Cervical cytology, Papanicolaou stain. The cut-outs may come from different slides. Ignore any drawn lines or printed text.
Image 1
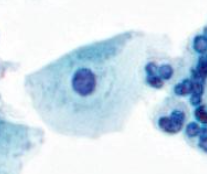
The finding here is intermediate squamous cell(s).
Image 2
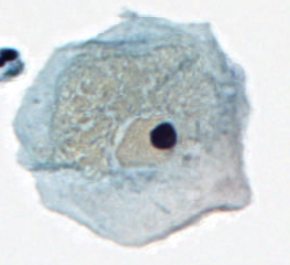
Interpretation: intermediate squamous cell(s).
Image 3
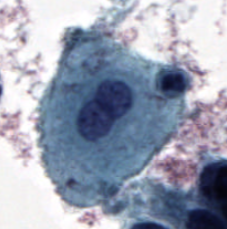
Read as atypical squamous cells of undetermined significance (ASC-US).
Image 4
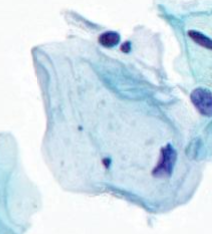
Intermediate squamous cell(s). Category: normal cellular component.
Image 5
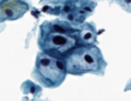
Interpretation: low-grade squamous intraepithelial lesion (LSIL).
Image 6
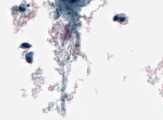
Candida spp.